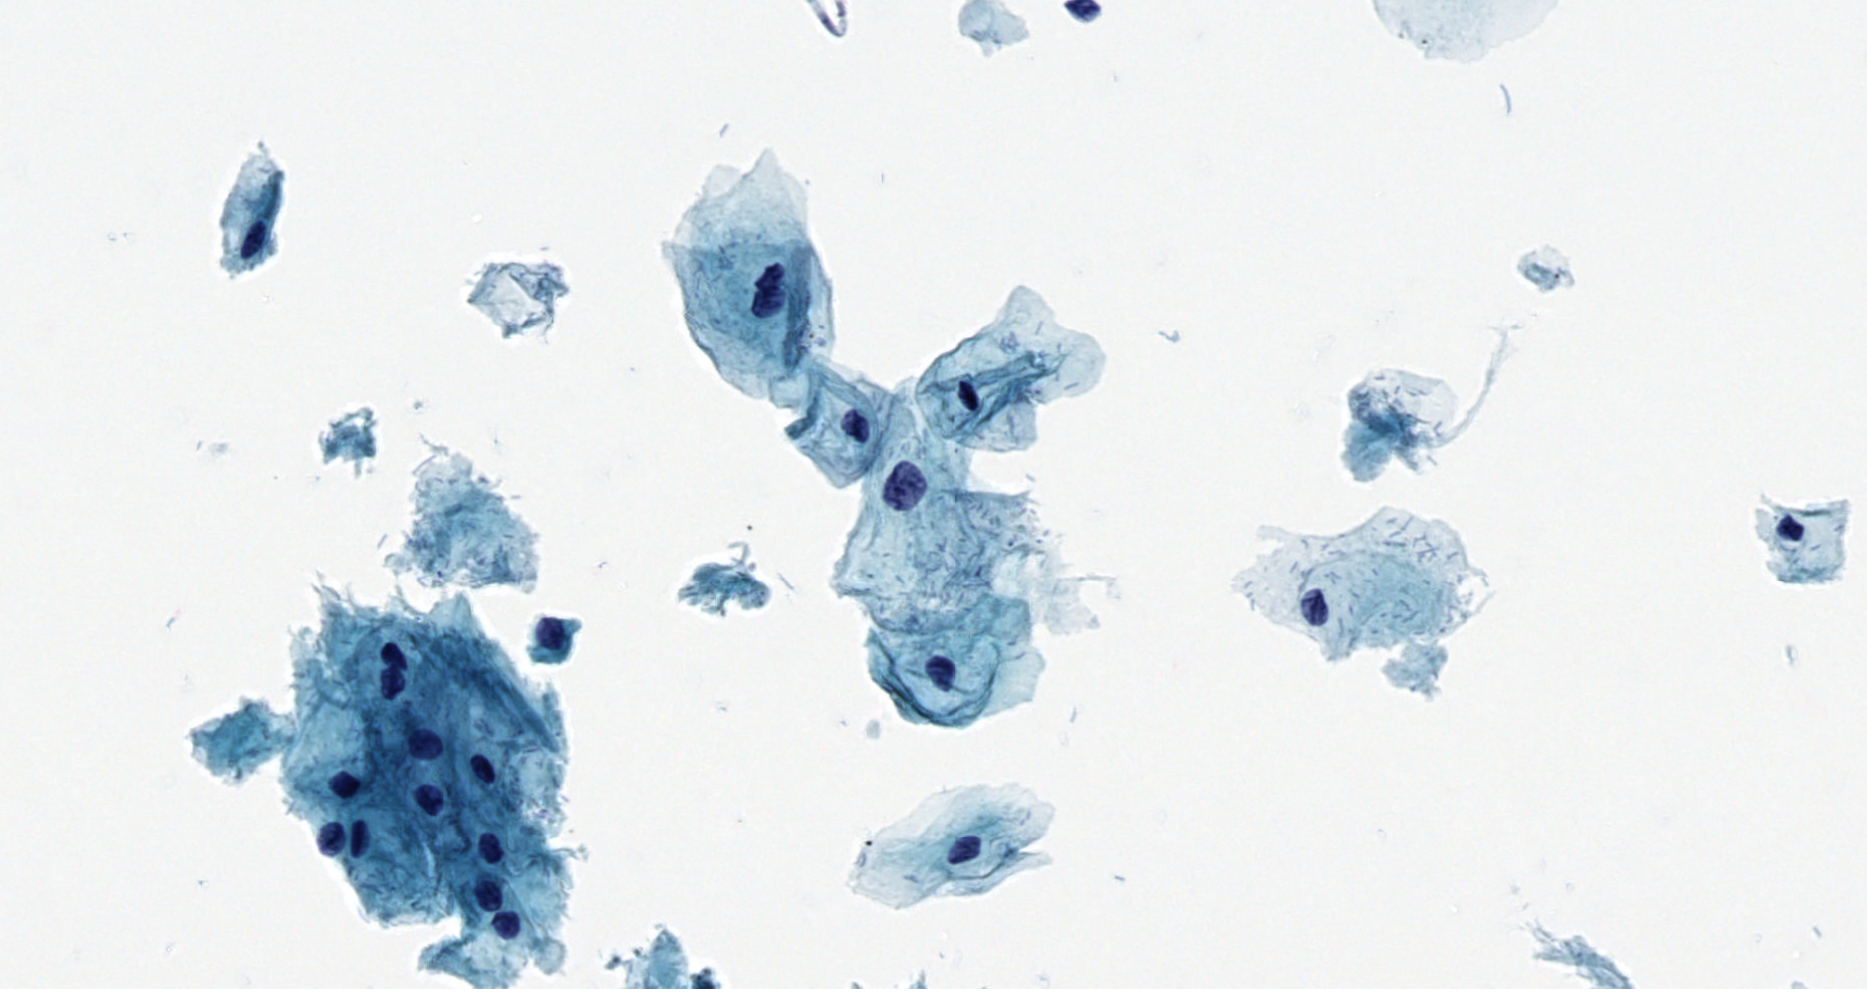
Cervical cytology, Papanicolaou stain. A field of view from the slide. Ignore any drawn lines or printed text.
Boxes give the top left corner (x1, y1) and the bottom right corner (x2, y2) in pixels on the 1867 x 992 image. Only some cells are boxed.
Intermediate squamous cell(s) at x1=629, y1=133, x2=873, y2=430
Intermediate squamous cell(s) at x1=826, y1=747, x2=1084, y2=928